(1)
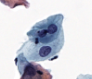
Cervical cytology, Papanicolaou stain.
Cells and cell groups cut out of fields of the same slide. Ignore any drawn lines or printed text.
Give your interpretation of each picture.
Read as LSIL.
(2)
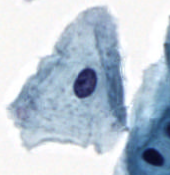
Read as intermediate squamous cell(s).
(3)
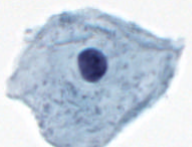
The finding here is intermediate squamous cell(s).
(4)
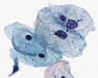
Seen here: LSIL (category: epithelial cell abnormality, squamous).
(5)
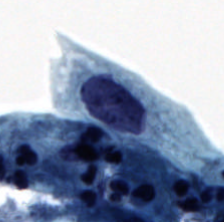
LSIL. Category: epithelial cell abnormality, squamous.